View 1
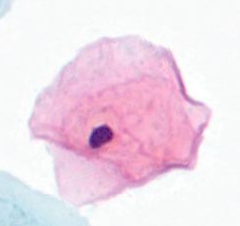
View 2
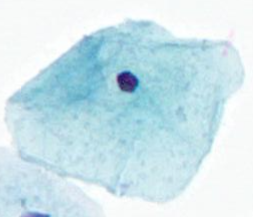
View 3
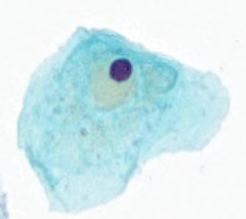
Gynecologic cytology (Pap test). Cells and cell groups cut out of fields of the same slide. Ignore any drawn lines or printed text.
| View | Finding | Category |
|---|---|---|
| 1 | superficial squamous cell(s) | normal cellular component |
| 2 | intermediate squamous cell(s) | normal cellular component |
| 3 | superficial squamous cell(s) | normal cellular component |